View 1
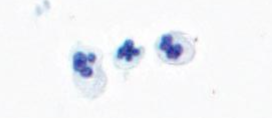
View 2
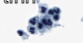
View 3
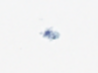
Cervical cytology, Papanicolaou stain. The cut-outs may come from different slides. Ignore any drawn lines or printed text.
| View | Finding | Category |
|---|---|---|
| 1 | polymorphonuclear neutrophil(s) | - |
| 2 | polymorphonuclear neutrophil(s) | - |
| 3 | Trichomonas vaginalis | organism |